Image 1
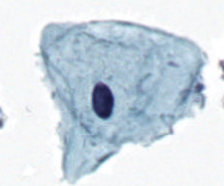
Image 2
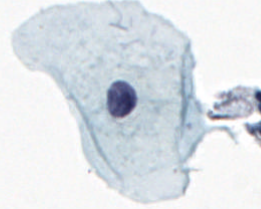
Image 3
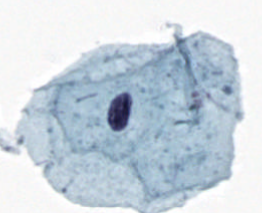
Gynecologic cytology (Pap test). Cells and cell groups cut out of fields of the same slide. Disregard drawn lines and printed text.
Image 1: intermediate squamous cell(s)
Image 2: intermediate squamous cell(s)
Image 3: intermediate squamous cell(s)